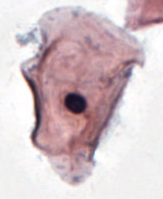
Cervical cytology, Papanicolaou stain.
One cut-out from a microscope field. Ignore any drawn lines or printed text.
This shows superficial squamous cell(s).